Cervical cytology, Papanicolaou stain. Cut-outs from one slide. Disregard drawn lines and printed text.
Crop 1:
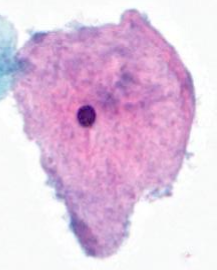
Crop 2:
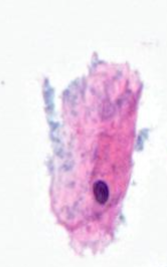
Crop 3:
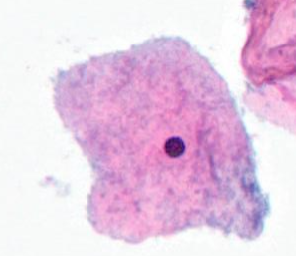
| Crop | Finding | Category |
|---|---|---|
| 1 | Gardnerella vaginalis (shift in flora suggestive of bacterial vaginosis) | organism |
| 2 | Gardnerella vaginalis (shift in flora suggestive of bacterial vaginosis) | organism |
| 3 | Gardnerella vaginalis (shift in flora suggestive of bacterial vaginosis) | organism |